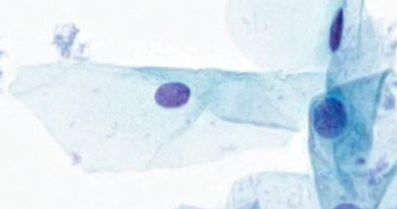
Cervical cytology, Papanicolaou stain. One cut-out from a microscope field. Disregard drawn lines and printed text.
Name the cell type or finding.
Seen here: low-grade squamous intraepithelial lesion (LSIL) (category: epithelial cell abnormality, squamous).